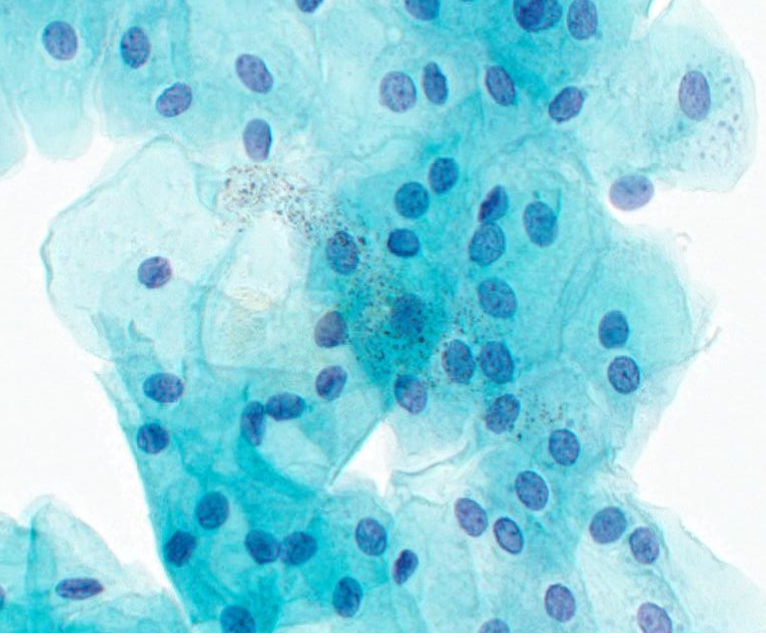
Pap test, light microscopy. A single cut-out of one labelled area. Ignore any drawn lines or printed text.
Interpretation: intermediate squamous cell(s).